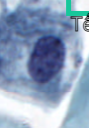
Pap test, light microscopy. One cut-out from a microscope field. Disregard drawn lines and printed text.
Finding: squamous metaplasia
Category: non-neoplastic finding